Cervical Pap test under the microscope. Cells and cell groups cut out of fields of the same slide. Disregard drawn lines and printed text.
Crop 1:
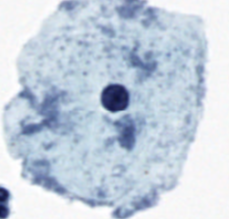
Read as superficial squamous cell(s).
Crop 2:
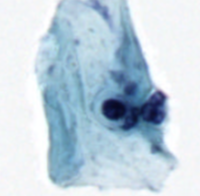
Superficial squamous cell(s). Category: normal cellular component.
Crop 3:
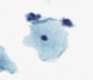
The finding here is superficial squamous cell(s).
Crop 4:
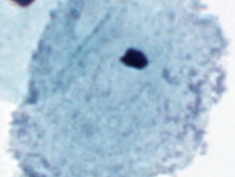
The finding here is superficial squamous cell(s).
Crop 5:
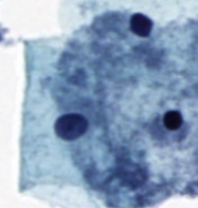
Gardnerella vaginalis.